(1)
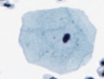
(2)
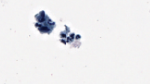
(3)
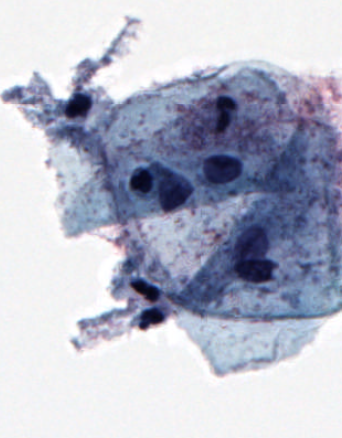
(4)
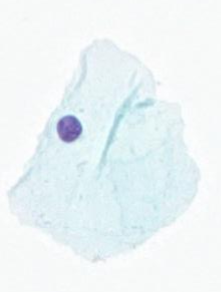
Cervical cytology, Papanicolaou stain.
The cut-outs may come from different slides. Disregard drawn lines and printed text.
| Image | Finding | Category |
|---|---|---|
| 1 | superficial squamous cell(s) | normal cellular component |
| 2 | neutrophil(s) | - |
| 3 | intermediate squamous cell(s) | normal cellular component |
| 4 | intermediate squamous cell(s) | normal cellular component |